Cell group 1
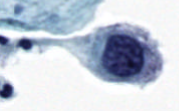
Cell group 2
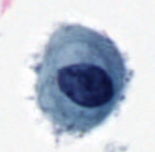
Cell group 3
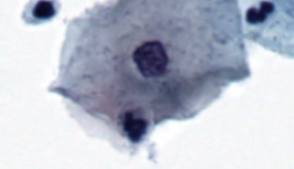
Gynecologic cytology (Pap test).
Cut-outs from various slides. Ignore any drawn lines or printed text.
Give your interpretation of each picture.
Cell group 1: atypical squamous cells, cannot exclude HSIL (ASC-H)
Cell group 2: atypical squamous cells, cannot exclude HSIL (ASC-H)
Cell group 3: intermediate squamous cell(s)